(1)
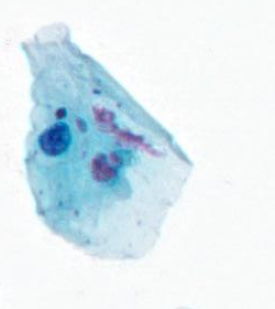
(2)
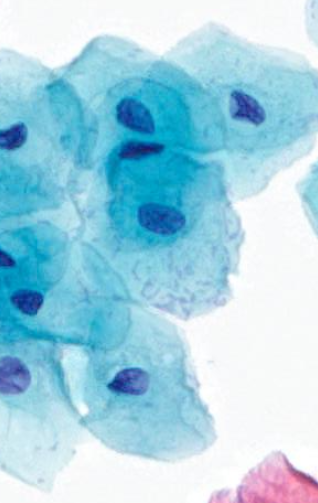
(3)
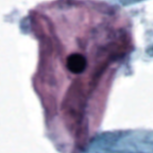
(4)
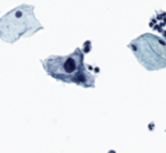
Papanicolaou-stained cervical cytology.
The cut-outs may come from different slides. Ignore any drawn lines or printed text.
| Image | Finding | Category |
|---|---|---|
| 1 | intermediate squamous cell(s) | normal cellular component |
| 2 | intermediate squamous cell(s) | normal cellular component |
| 3 | superficial squamous cell(s) | normal cellular component |
| 4 | LSIL | epithelial cell abnormality, squamous |